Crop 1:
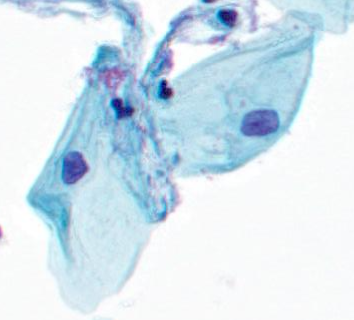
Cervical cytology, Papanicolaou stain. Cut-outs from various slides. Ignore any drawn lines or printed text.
Seen here: intermediate squamous cell(s) (category: normal cellular component).
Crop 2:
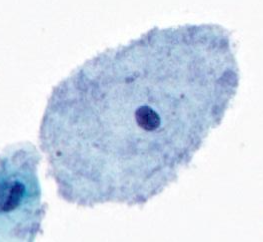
Read as Gardnerella vaginalis.
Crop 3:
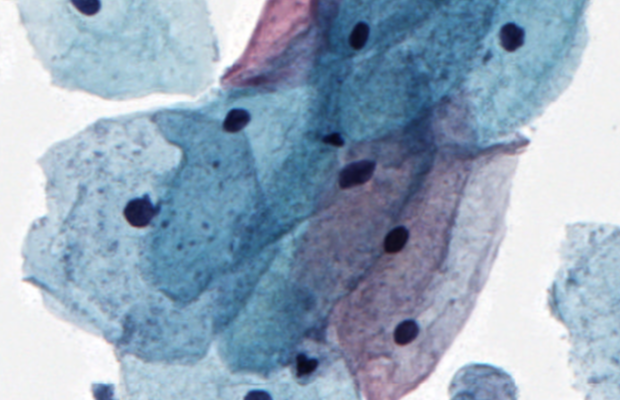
Superficial squamous cell(s). Category: normal cellular component.